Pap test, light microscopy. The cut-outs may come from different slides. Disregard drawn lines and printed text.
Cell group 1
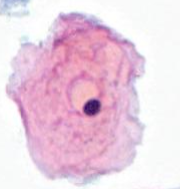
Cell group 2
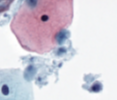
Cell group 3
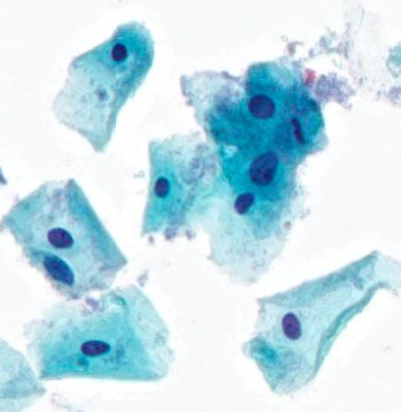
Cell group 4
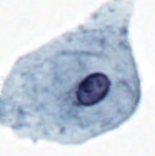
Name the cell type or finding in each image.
Cell group 1: superficial squamous cell(s)
Cell group 2: Trichomonas vaginalis
Cell group 3: intermediate squamous cell(s)
Cell group 4: intermediate squamous cell(s)